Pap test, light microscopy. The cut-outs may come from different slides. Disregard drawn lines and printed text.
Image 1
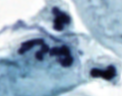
Finding: neutrophil(s)
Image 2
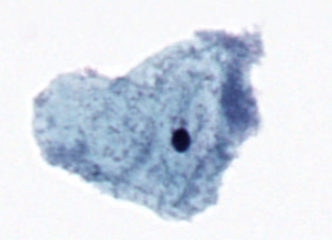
Finding: shift in flora suggestive of bacterial vaginosis
Category: organism
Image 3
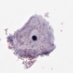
Finding: superficial squamous cell(s)
Category: normal cellular component
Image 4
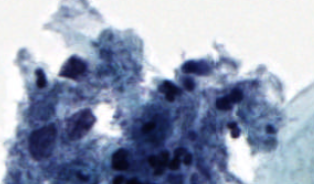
Finding: neutrophil(s)